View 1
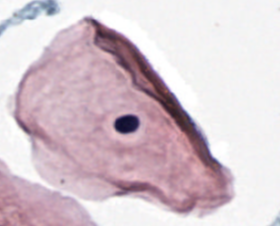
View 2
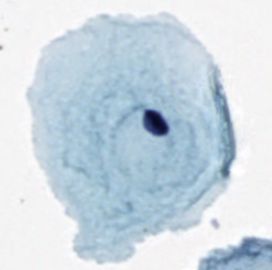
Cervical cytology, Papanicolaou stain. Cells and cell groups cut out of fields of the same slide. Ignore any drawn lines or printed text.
{"view_1": "superficial squamous cell(s)", "view_2": "superficial squamous cell(s)"}